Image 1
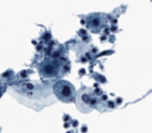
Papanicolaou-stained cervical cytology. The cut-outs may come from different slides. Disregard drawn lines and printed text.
Squamous metaplasia. Category: non-neoplastic finding.
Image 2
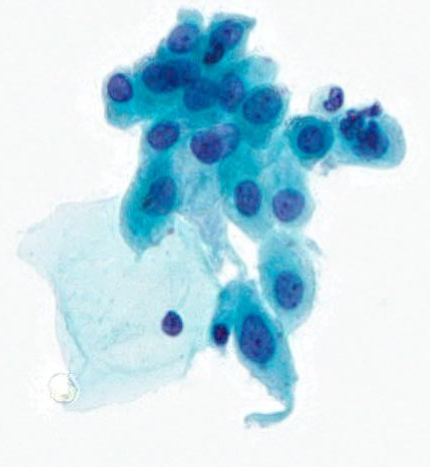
Squamous metaplasia. Category: non-neoplastic finding.
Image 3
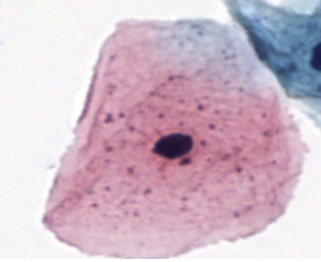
Superficial squamous cell(s). Category: normal cellular component.
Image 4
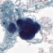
The finding here is atypical glandular cells, not otherwise specified (AGC-NOS).